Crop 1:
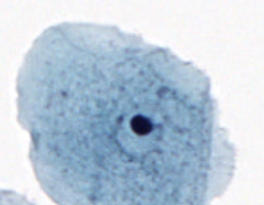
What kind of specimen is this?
Papanicolaou-stained cervical cytology.
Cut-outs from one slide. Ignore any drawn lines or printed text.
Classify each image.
Read as superficial squamous cell(s).
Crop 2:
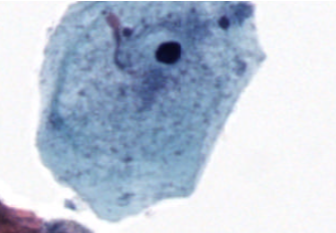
Superficial squamous cell(s). Category: normal cellular component.
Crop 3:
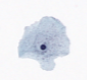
This shows superficial squamous cell(s).
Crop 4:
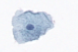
Interpretation: superficial squamous cell(s).
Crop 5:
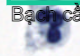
Interpretation: neutrophil(s).